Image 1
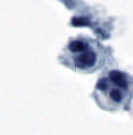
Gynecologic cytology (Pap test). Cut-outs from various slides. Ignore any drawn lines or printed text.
Finding: polymorphonuclear neutrophil(s)
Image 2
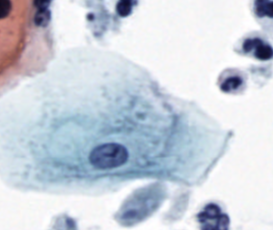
Finding: intermediate squamous cell(s)
Category: normal cellular component
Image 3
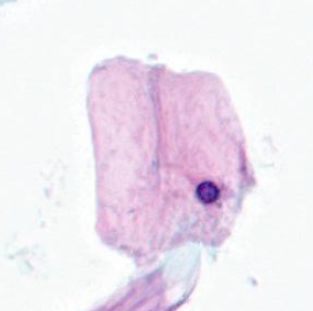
Finding: superficial squamous cell(s)
Category: normal cellular component